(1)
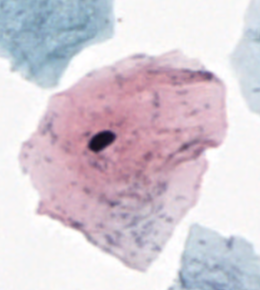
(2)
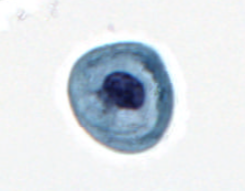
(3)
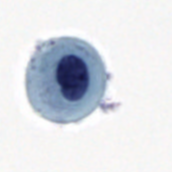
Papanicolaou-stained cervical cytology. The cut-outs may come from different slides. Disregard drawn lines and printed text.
Image 1: superficial squamous cell(s)
Image 2: squamous cell(s) with a perinuclear halo
Image 3: atypical squamous cells, cannot exclude HSIL (ASC-H)